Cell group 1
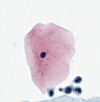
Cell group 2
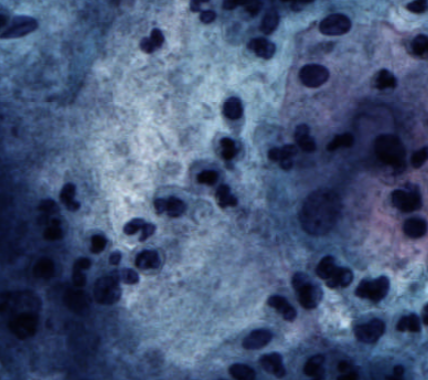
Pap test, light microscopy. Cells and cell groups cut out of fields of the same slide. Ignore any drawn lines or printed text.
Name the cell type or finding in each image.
Cell group 1: superficial squamous cell(s)
Cell group 2: polymorphonuclear neutrophil(s)